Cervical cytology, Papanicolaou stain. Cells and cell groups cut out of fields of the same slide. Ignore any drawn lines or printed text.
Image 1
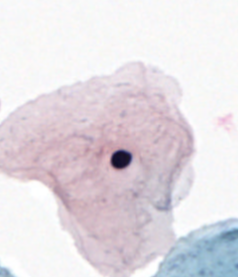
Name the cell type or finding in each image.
Superficial squamous cell(s).
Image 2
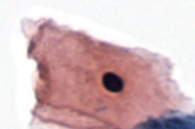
Read as superficial squamous cell(s).
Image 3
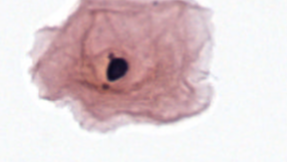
Read as superficial squamous cell(s).